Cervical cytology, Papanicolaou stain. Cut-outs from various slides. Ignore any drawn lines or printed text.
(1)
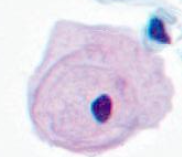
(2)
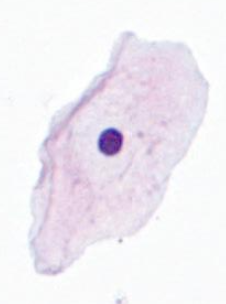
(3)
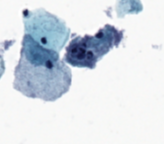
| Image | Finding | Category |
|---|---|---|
| 1 | superficial squamous cell(s) | normal cellular component |
| 2 | superficial squamous cell(s) | normal cellular component |
| 3 | shift in flora suggestive of bacterial vaginosis | organism |